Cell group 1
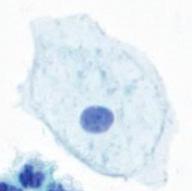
Gynecologic cytology (Pap test).
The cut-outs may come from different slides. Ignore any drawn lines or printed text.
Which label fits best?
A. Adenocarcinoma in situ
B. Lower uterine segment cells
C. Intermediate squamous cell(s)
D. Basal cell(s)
C. Intermediate squamous cell(s)
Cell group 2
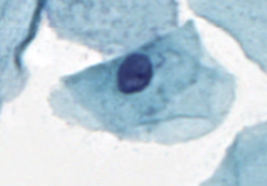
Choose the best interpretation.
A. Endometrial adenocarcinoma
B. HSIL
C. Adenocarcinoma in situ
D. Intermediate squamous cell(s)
D. Intermediate squamous cell(s)